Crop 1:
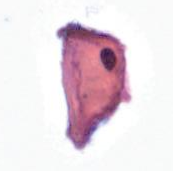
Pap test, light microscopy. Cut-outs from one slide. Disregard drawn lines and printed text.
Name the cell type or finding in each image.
Interpretation: superficial squamous cell(s).
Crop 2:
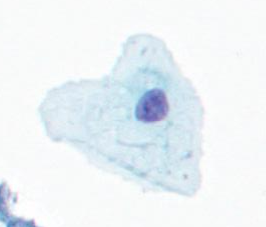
Read as intermediate squamous cell(s).
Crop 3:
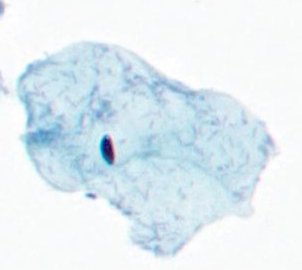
This shows superficial squamous cell(s).
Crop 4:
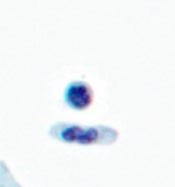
Interpretation: polymorphonuclear neutrophil(s).